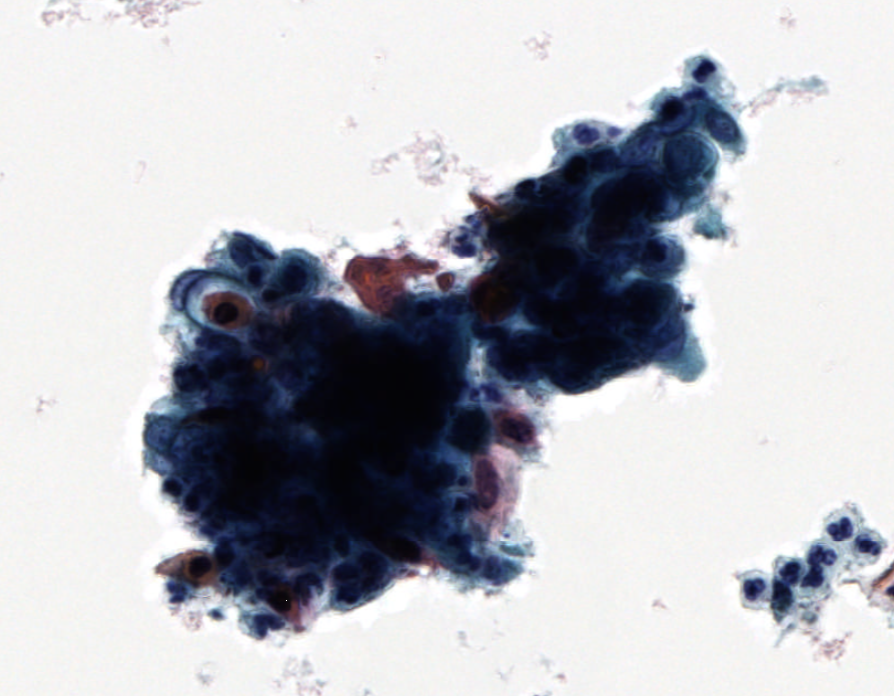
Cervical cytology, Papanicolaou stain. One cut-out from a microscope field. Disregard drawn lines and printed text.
Interpretation: squamous cell carcinoma (SCC).